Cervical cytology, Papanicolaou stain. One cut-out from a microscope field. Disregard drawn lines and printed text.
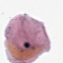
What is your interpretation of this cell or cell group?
Superficial squamous cell(s). Category: normal cellular component.